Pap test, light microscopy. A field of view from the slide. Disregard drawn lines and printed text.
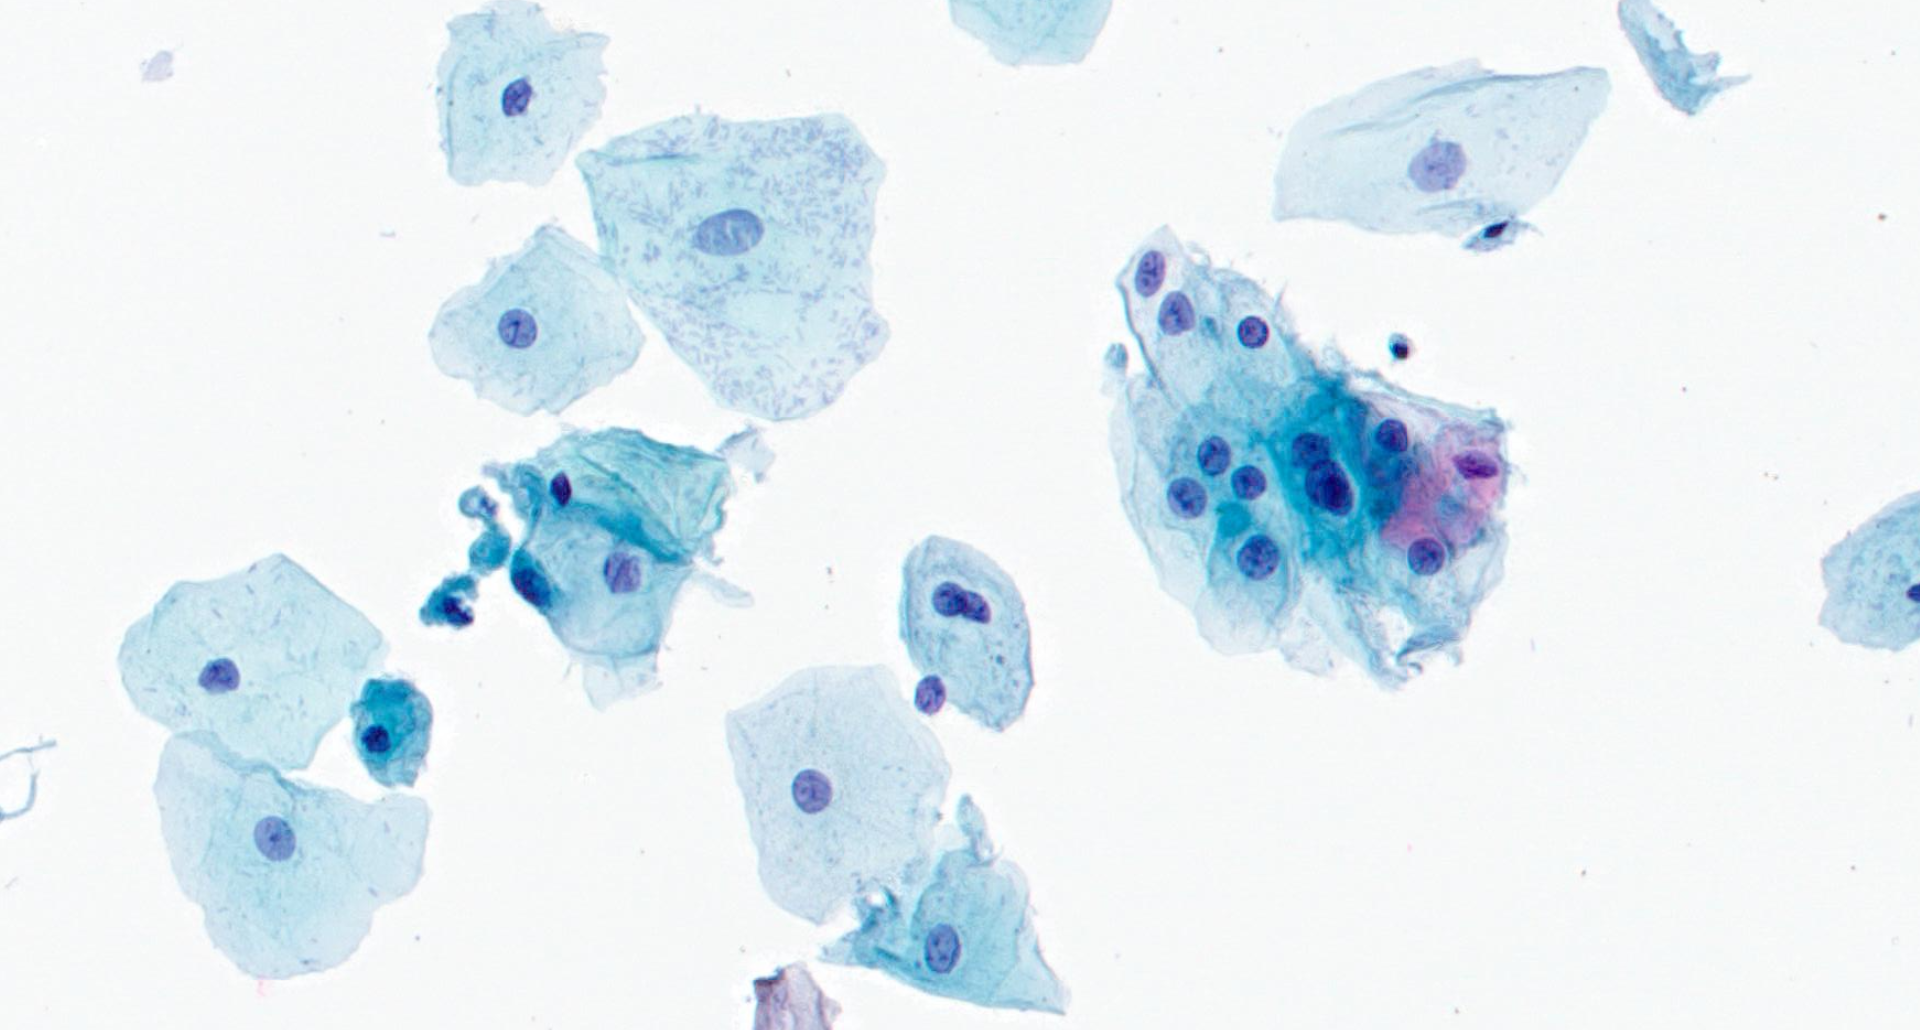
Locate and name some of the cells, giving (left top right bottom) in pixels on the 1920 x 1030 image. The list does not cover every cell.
1. Intermediate squamous cell(s): (99 541 444 1010)
2. Intermediate squamous cell(s): (399 216 663 433)
3. Intermediate squamous cell(s): (422 0 620 196)
4. Intermediate squamous cell(s): (458 412 738 708)
5. Intermediate squamous cell(s): (566 101 911 442)
6. Intermediate squamous cell(s): (683 509 1114 1026)
7. Intermediate squamous cell(s): (1270 22 1631 259)